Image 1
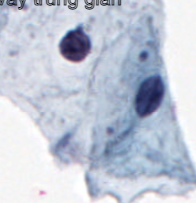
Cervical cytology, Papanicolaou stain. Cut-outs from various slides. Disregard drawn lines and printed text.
The finding here is intermediate squamous cell(s).
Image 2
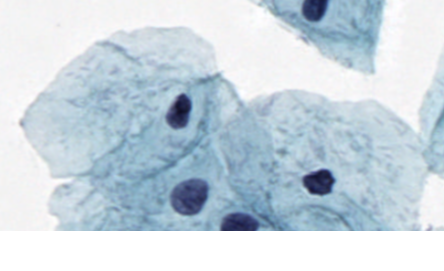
Seen here: intermediate squamous cell(s) (category: normal cellular component).
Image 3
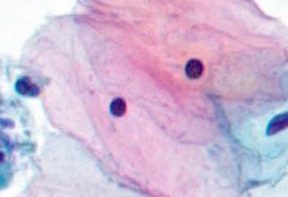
The finding here is superficial squamous cell(s).
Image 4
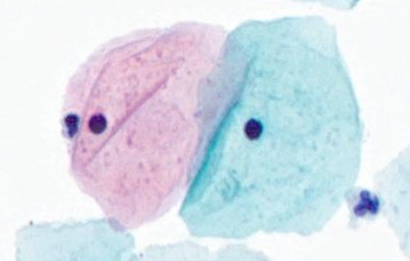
This shows superficial squamous cell(s).